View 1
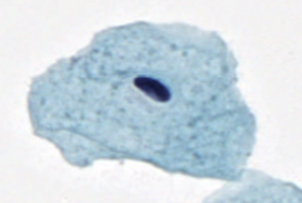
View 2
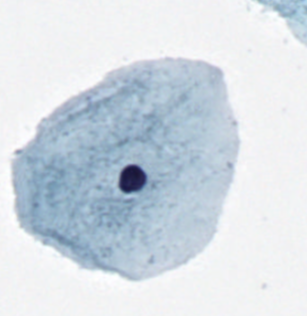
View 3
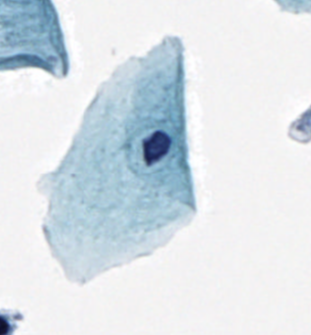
Gynecologic cytology (Pap test).
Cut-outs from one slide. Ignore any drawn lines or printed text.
{"view_1": "superficial squamous cell(s)", "view_2": "superficial squamous cell(s)", "view_3": "intermediate squamous cell(s)"}